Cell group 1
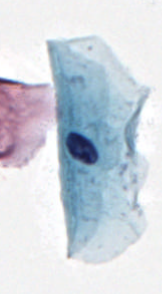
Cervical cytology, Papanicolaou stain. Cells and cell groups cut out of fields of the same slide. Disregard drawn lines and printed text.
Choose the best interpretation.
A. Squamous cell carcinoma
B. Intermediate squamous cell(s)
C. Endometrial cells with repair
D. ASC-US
B. Intermediate squamous cell(s)
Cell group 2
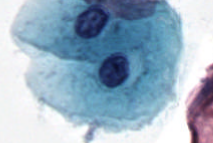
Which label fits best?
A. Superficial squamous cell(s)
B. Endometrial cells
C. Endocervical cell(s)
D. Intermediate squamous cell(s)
D. Intermediate squamous cell(s)
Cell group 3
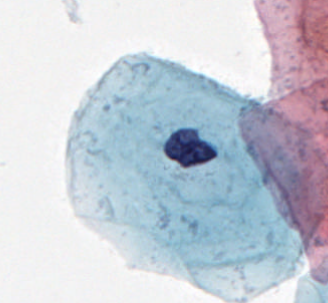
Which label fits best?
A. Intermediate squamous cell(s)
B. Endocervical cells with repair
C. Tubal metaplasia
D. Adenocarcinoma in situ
A. Intermediate squamous cell(s)